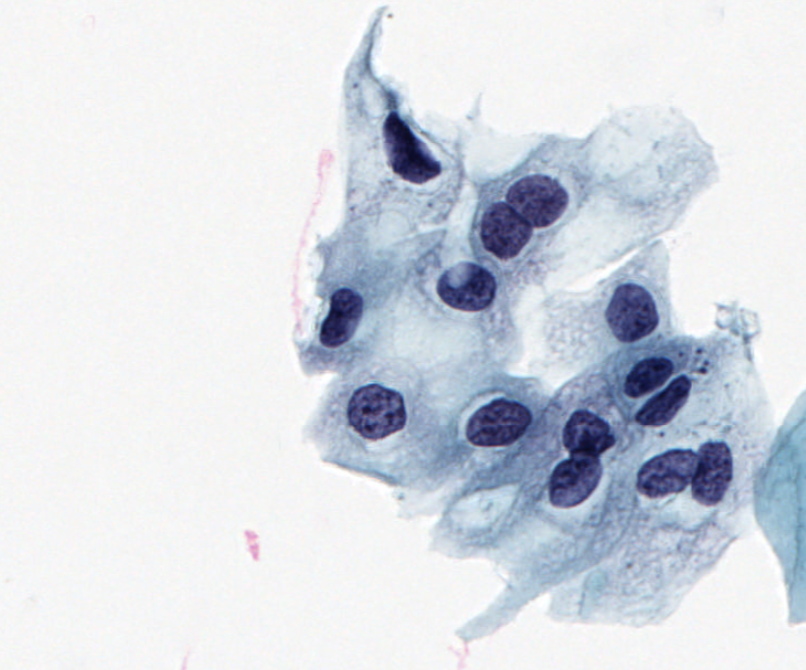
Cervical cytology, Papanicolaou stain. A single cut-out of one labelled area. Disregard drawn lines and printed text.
{"finding": "LSIL", "category": "epithelial cell abnormality, squamous"}